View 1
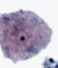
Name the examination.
Cervical cytology, Papanicolaou stain.
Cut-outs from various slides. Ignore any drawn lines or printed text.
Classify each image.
The finding here is Gardnerella vaginalis.
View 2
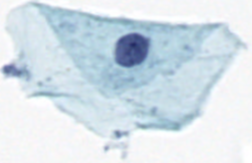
Seen here: intermediate squamous cell(s) (category: normal cellular component).
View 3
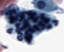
Read as polymorphonuclear neutrophil(s).
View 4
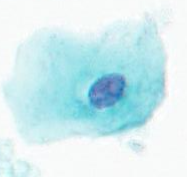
Intermediate squamous cell(s).